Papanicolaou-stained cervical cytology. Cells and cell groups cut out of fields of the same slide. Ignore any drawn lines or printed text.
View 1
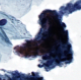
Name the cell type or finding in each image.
Interpretation: endometrial cells.
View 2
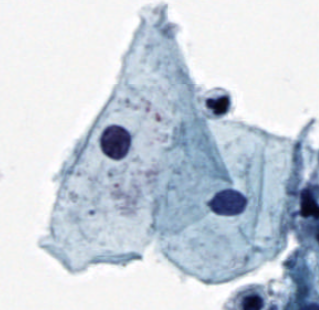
Read as intermediate squamous cell(s).
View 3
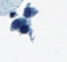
Interpretation: squamous metaplasia.
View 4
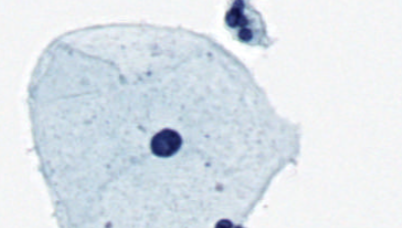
Read as superficial squamous cell(s).
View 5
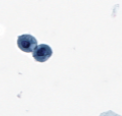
This shows basal cell(s).
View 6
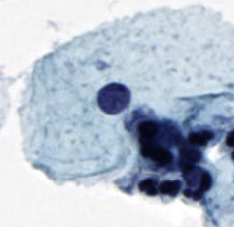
Seen here: intermediate squamous cell(s) (category: normal cellular component).
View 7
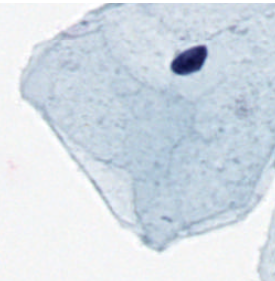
This shows intermediate squamous cell(s).
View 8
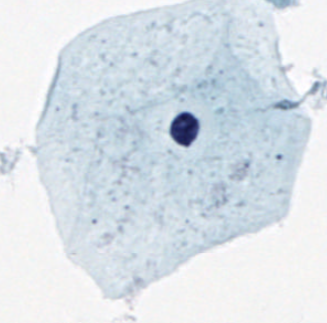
Interpretation: superficial squamous cell(s).